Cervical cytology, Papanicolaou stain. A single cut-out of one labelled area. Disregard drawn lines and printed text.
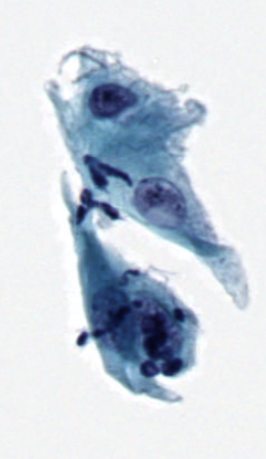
Finding: squamous cell(s) with repair
Category: non-neoplastic finding